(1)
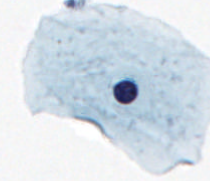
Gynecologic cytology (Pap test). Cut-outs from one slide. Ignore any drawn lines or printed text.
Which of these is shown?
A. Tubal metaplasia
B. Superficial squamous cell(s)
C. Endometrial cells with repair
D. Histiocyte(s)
B. Superficial squamous cell(s)
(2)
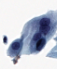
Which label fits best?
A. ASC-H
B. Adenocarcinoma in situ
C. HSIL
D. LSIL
D. LSIL